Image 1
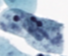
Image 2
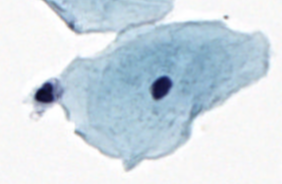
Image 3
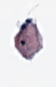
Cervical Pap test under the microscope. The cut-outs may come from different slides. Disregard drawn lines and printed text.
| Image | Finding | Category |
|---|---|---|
| 1 | Gardnerella vaginalis | organism |
| 2 | superficial squamous cell(s) | normal cellular component |
| 3 | superficial squamous cell(s) | normal cellular component |